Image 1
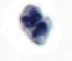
Papanicolaou-stained cervical cytology.
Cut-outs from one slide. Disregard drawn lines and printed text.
Read as neutrophil(s).
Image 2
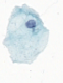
Read as intermediate squamous cell(s).
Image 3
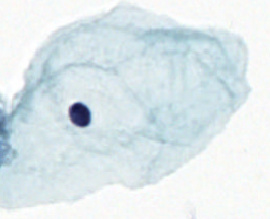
Superficial squamous cell(s). Category: normal cellular component.
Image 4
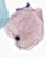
Superficial squamous cell(s). Category: normal cellular component.
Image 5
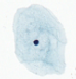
This shows superficial squamous cell(s).